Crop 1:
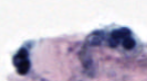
Pap test, light microscopy.
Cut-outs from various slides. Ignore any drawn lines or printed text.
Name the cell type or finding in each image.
The finding here is neutrophil(s).
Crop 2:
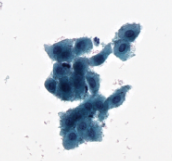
Read as squamous metaplasia.
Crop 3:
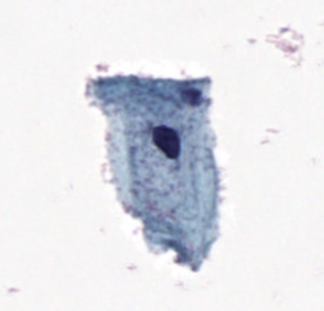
Read as superficial squamous cell(s).
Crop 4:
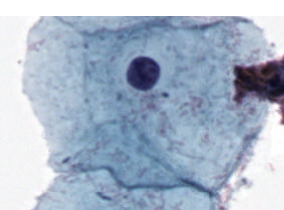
The finding here is intermediate squamous cell(s).
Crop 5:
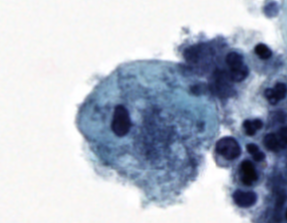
This shows Gardnerella vaginalis (shift in flora suggestive of bacterial vaginosis).